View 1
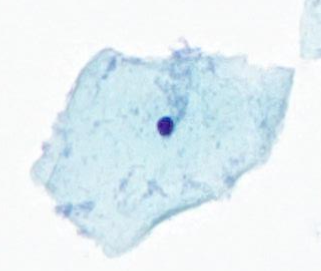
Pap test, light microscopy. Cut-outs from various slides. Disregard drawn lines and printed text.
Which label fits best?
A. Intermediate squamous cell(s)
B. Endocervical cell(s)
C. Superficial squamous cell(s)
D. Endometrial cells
A. Intermediate squamous cell(s)
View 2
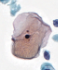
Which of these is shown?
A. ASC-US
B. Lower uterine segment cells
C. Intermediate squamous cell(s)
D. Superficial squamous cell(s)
D. Superficial squamous cell(s)
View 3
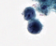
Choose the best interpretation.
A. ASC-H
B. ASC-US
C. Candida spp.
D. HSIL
A. ASC-H